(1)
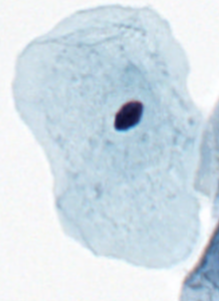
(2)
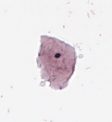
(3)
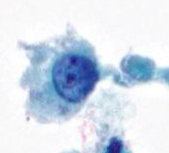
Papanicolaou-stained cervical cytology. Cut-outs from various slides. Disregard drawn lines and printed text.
Image 1: superficial squamous cell(s)
Image 2: superficial squamous cell(s)
Image 3: high-grade squamous intraepithelial lesion (HSIL)